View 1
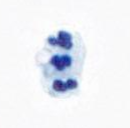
Gynecologic cytology (Pap test).
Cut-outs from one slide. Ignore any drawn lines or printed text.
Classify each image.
Read as neutrophil(s).
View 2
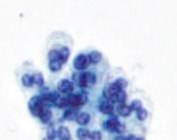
This shows neutrophil(s).
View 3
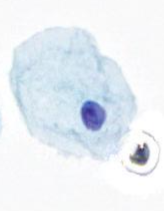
This shows intermediate squamous cell(s).
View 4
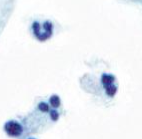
The finding here is neutrophil(s).
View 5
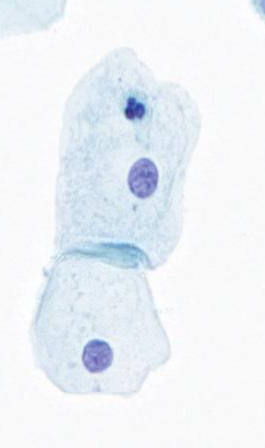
Read as intermediate squamous cell(s).
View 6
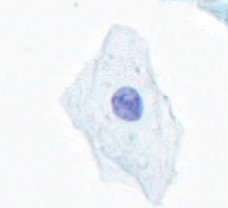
Intermediate squamous cell(s). Category: normal cellular component.
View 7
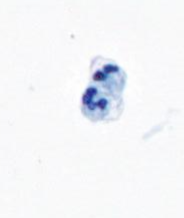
The finding here is neutrophil(s).
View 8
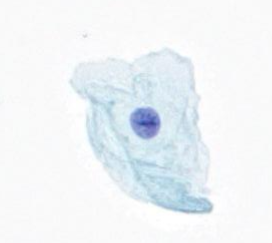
Intermediate squamous cell(s).